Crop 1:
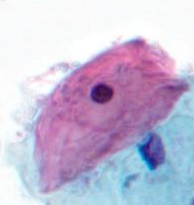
Papanicolaou-stained cervical cytology.
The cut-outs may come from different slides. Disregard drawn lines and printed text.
Superficial squamous cell(s). Category: normal cellular component.
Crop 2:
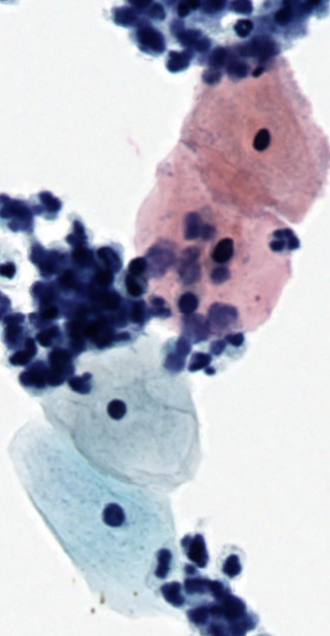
Read as superficial squamous cell(s).
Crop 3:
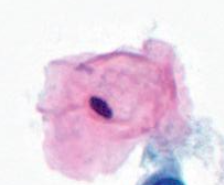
Interpretation: superficial squamous cell(s).
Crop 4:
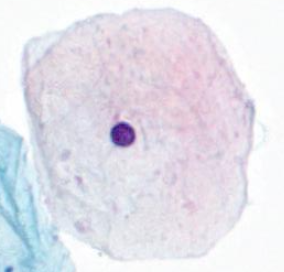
The finding here is superficial squamous cell(s).